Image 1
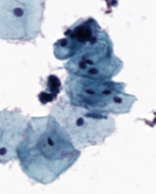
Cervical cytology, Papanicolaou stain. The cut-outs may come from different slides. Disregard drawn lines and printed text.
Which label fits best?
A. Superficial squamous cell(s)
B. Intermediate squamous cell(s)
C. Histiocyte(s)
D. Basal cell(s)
B. Intermediate squamous cell(s)
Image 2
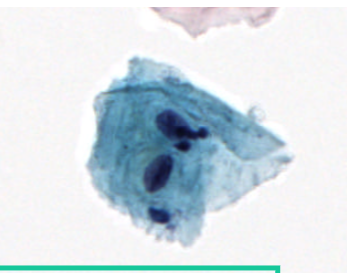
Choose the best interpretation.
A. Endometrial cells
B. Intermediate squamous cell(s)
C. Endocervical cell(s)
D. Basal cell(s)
B. Intermediate squamous cell(s)